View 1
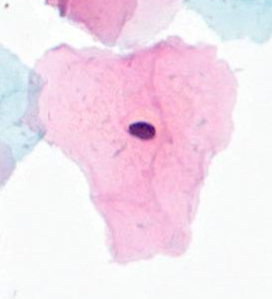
Cervical cytology, Papanicolaou stain.
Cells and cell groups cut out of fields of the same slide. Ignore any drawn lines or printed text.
Interpretation: superficial squamous cell(s).
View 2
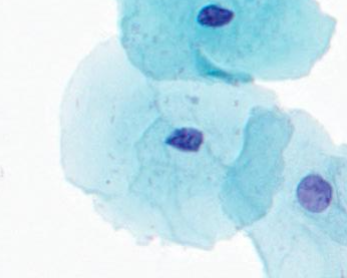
The finding here is intermediate squamous cell(s).
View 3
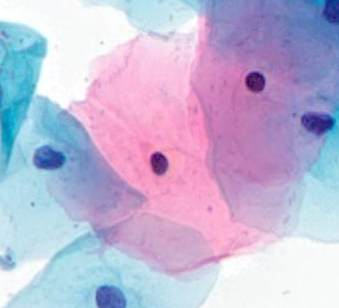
This shows superficial squamous cell(s).
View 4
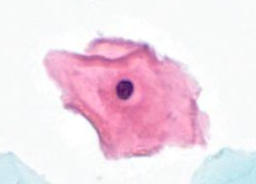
Interpretation: superficial squamous cell(s).
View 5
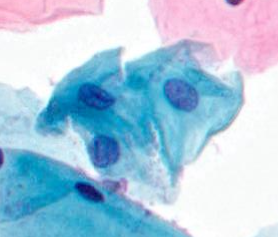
This shows intermediate squamous cell(s).
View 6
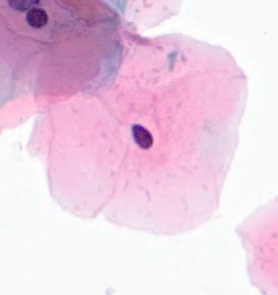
Seen here: superficial squamous cell(s) (category: normal cellular component).
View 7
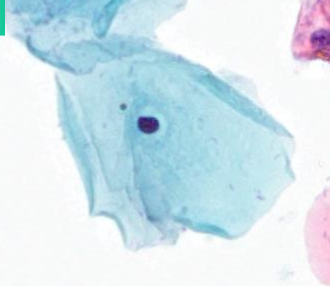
Seen here: superficial squamous cell(s) (category: normal cellular component).
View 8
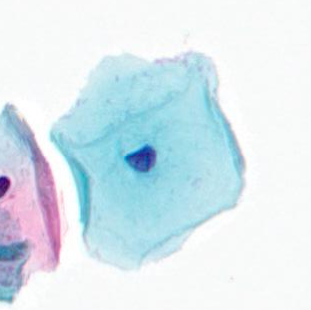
The finding here is intermediate squamous cell(s).